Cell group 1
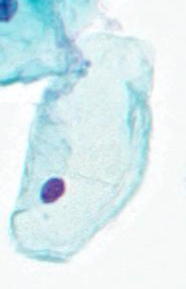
Pap test, light microscopy.
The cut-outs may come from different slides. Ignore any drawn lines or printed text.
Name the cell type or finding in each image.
Superficial squamous cell(s). Category: normal cellular component.
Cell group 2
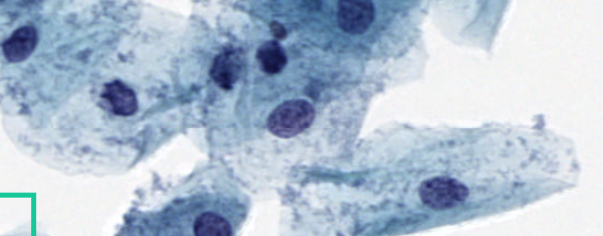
Interpretation: intermediate squamous cell(s).
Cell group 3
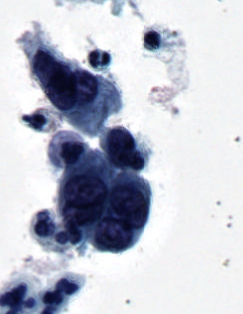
This shows atypical glandular cells, not otherwise specified (AGC-NOS).
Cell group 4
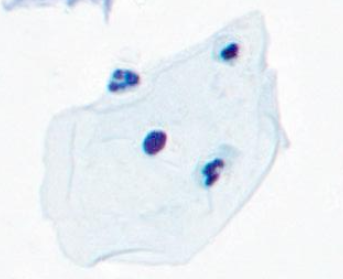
This shows superficial squamous cell(s).